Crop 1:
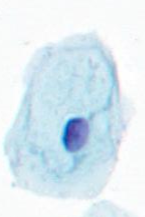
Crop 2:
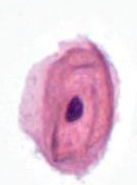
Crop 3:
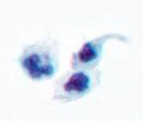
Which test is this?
Papanicolaou-stained cervical cytology.
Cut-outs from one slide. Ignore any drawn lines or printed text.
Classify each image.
Crop 1: intermediate squamous cell(s)
Crop 2: superficial squamous cell(s)
Crop 3: neutrophil(s)